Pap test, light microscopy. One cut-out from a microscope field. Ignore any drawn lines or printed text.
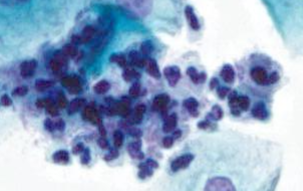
Neutrophil(s).